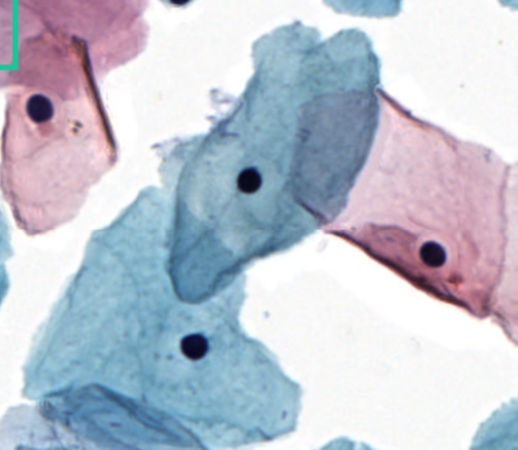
Cervical Pap test under the microscope.
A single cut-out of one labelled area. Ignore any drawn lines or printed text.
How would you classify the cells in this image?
Interpretation: superficial squamous cell(s).